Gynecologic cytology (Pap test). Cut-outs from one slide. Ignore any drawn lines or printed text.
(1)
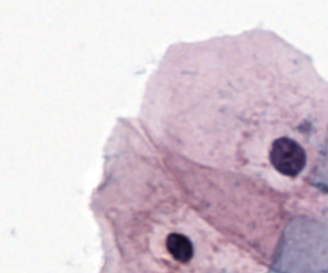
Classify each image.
The finding here is squamous cell(s) with a perinuclear halo.
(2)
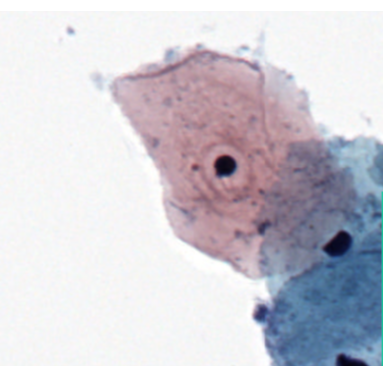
Seen here: shift in flora suggestive of bacterial vaginosis (category: organism).
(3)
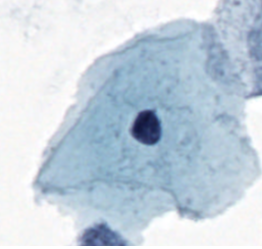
Superficial squamous cell(s). Category: normal cellular component.
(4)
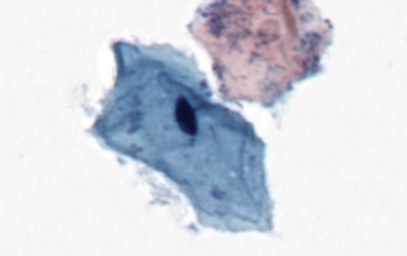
Read as shift in flora suggestive of bacterial vaginosis.
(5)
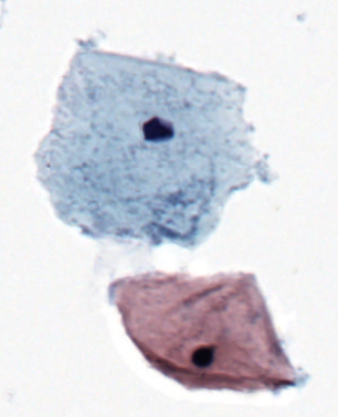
The finding here is superficial squamous cell(s).
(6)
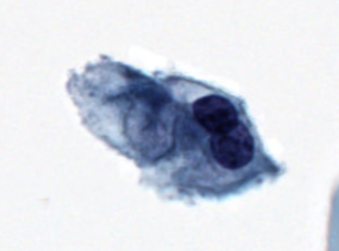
Read as LSIL.